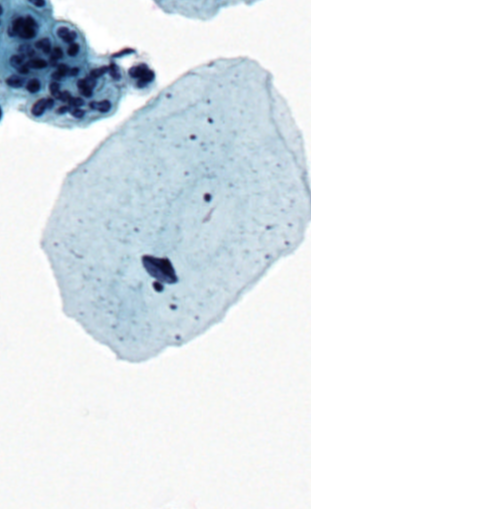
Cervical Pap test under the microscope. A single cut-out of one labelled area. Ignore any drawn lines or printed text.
{"finding": "superficial squamous cell(s)", "category": "normal cellular component"}